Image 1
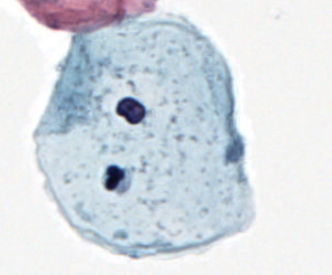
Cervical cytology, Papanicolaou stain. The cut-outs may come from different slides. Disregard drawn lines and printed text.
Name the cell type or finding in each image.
The finding here is intermediate squamous cell(s).
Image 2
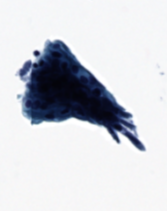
Read as endocervical glandular cell(s).
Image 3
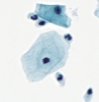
Interpretation: intermediate squamous cell(s).
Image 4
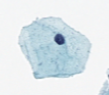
Seen here: intermediate squamous cell(s) (category: normal cellular component).
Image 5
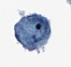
Interpretation: Gardnerella vaginalis (shift in flora suggestive of bacterial vaginosis).